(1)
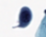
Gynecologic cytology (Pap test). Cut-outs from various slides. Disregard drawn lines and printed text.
The finding here is atypical squamous cells of undetermined significance (ASC-US).
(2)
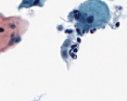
Interpretation: Trichomonas vaginalis.
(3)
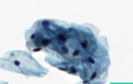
Seen here: atypical squamous cells of undetermined significance (ASC-US) (category: epithelial cell abnormality, squamous).